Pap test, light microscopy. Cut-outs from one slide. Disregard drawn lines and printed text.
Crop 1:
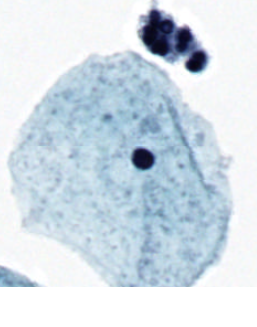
{"finding": "superficial squamous cell(s)", "category": "normal cellular component"}
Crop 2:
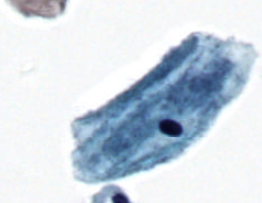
{"finding": "Gardnerella vaginalis", "category": "organism"}
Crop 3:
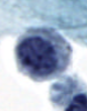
{"finding": "squamous metaplasia", "category": "non-neoplastic finding"}